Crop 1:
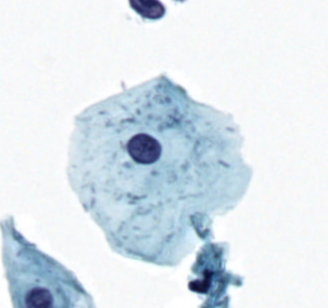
Pap test, light microscopy.
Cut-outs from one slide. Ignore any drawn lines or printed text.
This shows intermediate squamous cell(s).
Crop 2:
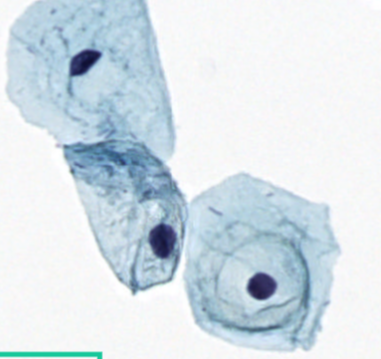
The finding here is intermediate squamous cell(s).
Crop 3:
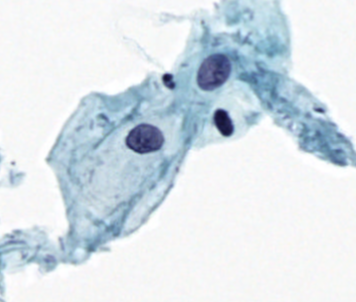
This shows intermediate squamous cell(s).
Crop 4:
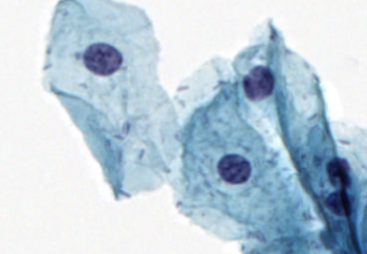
This shows intermediate squamous cell(s).
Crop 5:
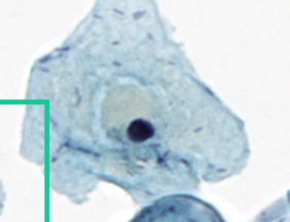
This shows superficial squamous cell(s).
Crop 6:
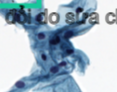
ASC-US.